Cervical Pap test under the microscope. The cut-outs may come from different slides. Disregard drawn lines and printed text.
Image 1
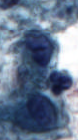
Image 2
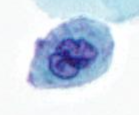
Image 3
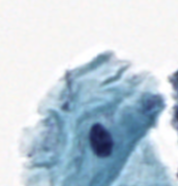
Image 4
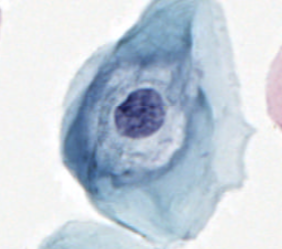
Image 1: atypical glandular cells, not otherwise specified (AGC-NOS)
Image 2: HSV-infected cell(s)
Image 3: intermediate squamous cell(s)
Image 4: low-grade squamous intraepithelial lesion (LSIL)